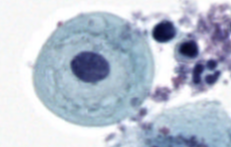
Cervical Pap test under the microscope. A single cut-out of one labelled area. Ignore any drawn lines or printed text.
Finding: parabasal cell(s)
Category: normal cellular component